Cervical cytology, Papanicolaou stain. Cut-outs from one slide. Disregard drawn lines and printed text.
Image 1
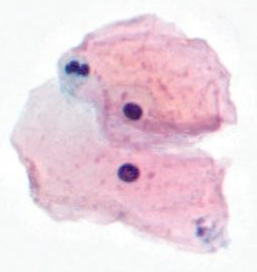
The finding here is superficial squamous cell(s).
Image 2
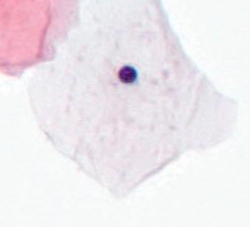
The finding here is superficial squamous cell(s).
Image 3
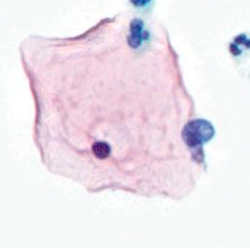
The finding here is superficial squamous cell(s).
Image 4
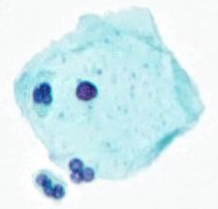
Seen here: superficial squamous cell(s) (category: normal cellular component).
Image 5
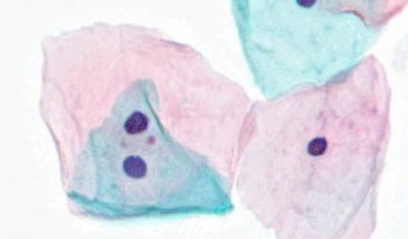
The finding here is superficial squamous cell(s).
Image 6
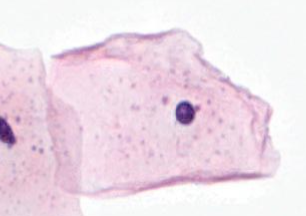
Interpretation: superficial squamous cell(s).